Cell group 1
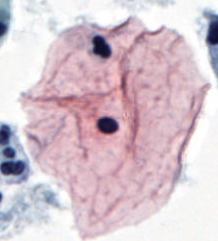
Papanicolaou-stained cervical cytology.
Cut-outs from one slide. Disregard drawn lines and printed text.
{"finding": "superficial squamous cell(s)", "category": "normal cellular component"}
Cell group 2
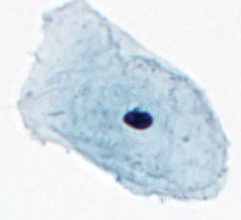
{"finding": "superficial squamous cell(s)", "category": "normal cellular component"}
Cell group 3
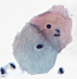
{"finding": "superficial squamous cell(s)", "category": "normal cellular component"}